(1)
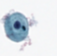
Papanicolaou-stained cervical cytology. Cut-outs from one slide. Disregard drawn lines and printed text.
Seen here: parabasal cell(s) (category: normal cellular component).
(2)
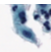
Read as squamous metaplasia.
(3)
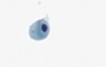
The finding here is parabasal cell(s).